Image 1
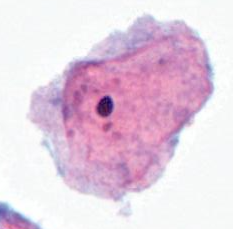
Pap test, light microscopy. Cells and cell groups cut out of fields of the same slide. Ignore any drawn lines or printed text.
Finding: superficial squamous cell(s)
Category: normal cellular component
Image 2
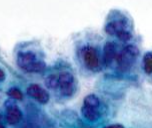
Finding: polymorphonuclear neutrophil(s)
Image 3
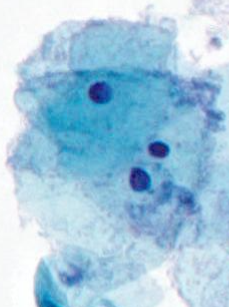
Finding: shift in flora suggestive of bacterial vaginosis
Category: organism
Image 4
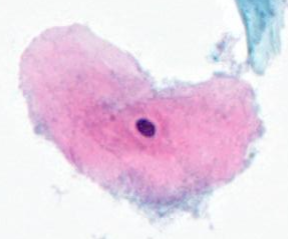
Finding: superficial squamous cell(s)
Category: normal cellular component
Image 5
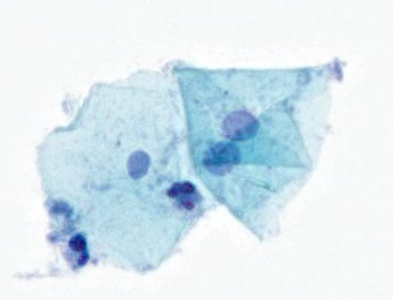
Finding: intermediate squamous cell(s)
Category: normal cellular component